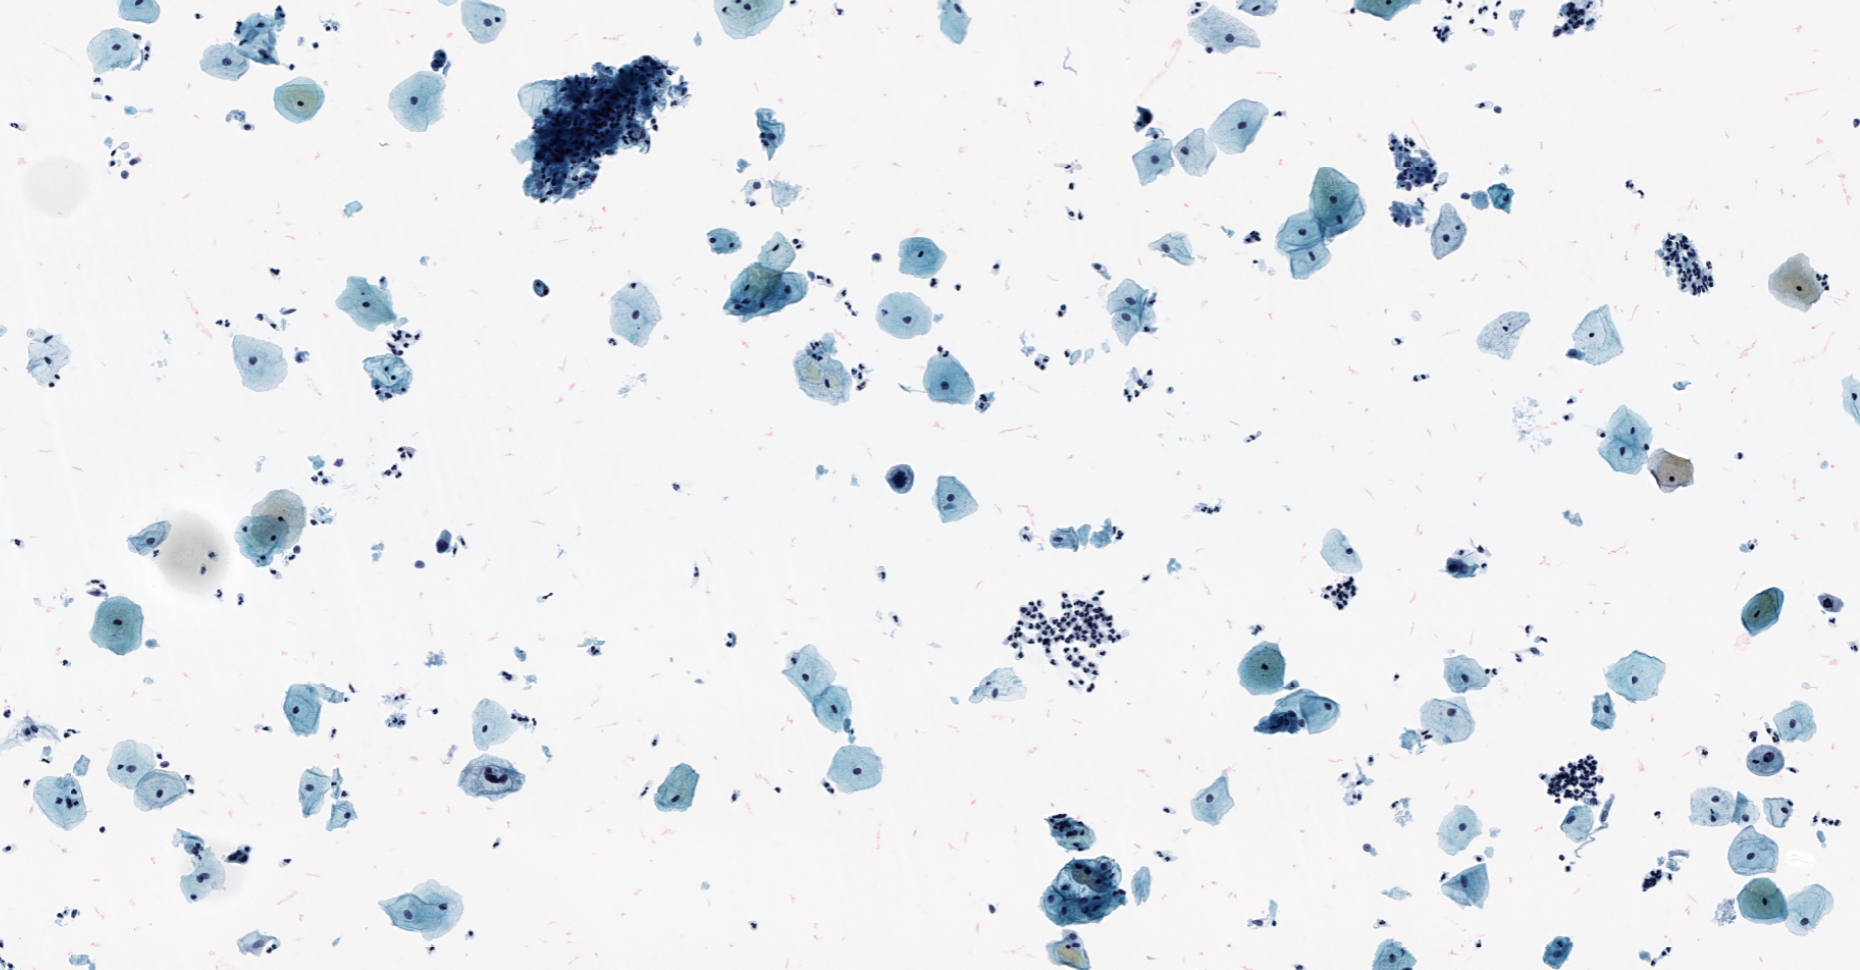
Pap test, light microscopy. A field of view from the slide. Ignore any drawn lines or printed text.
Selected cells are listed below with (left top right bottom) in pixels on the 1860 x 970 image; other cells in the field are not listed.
- (882 457 918 498): ASC-H